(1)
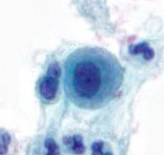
Cervical cytology, Papanicolaou stain.
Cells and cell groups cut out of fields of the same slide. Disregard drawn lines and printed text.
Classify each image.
Read as atypical squamous cells, cannot exclude HSIL (ASC-H).
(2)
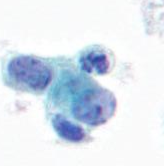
HSIL.
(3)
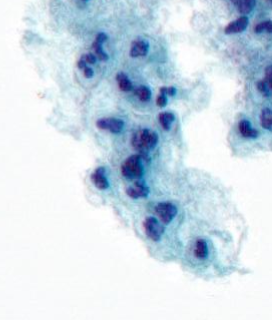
Interpretation: polymorphonuclear neutrophil(s).
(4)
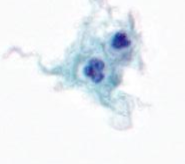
This shows polymorphonuclear neutrophil(s).